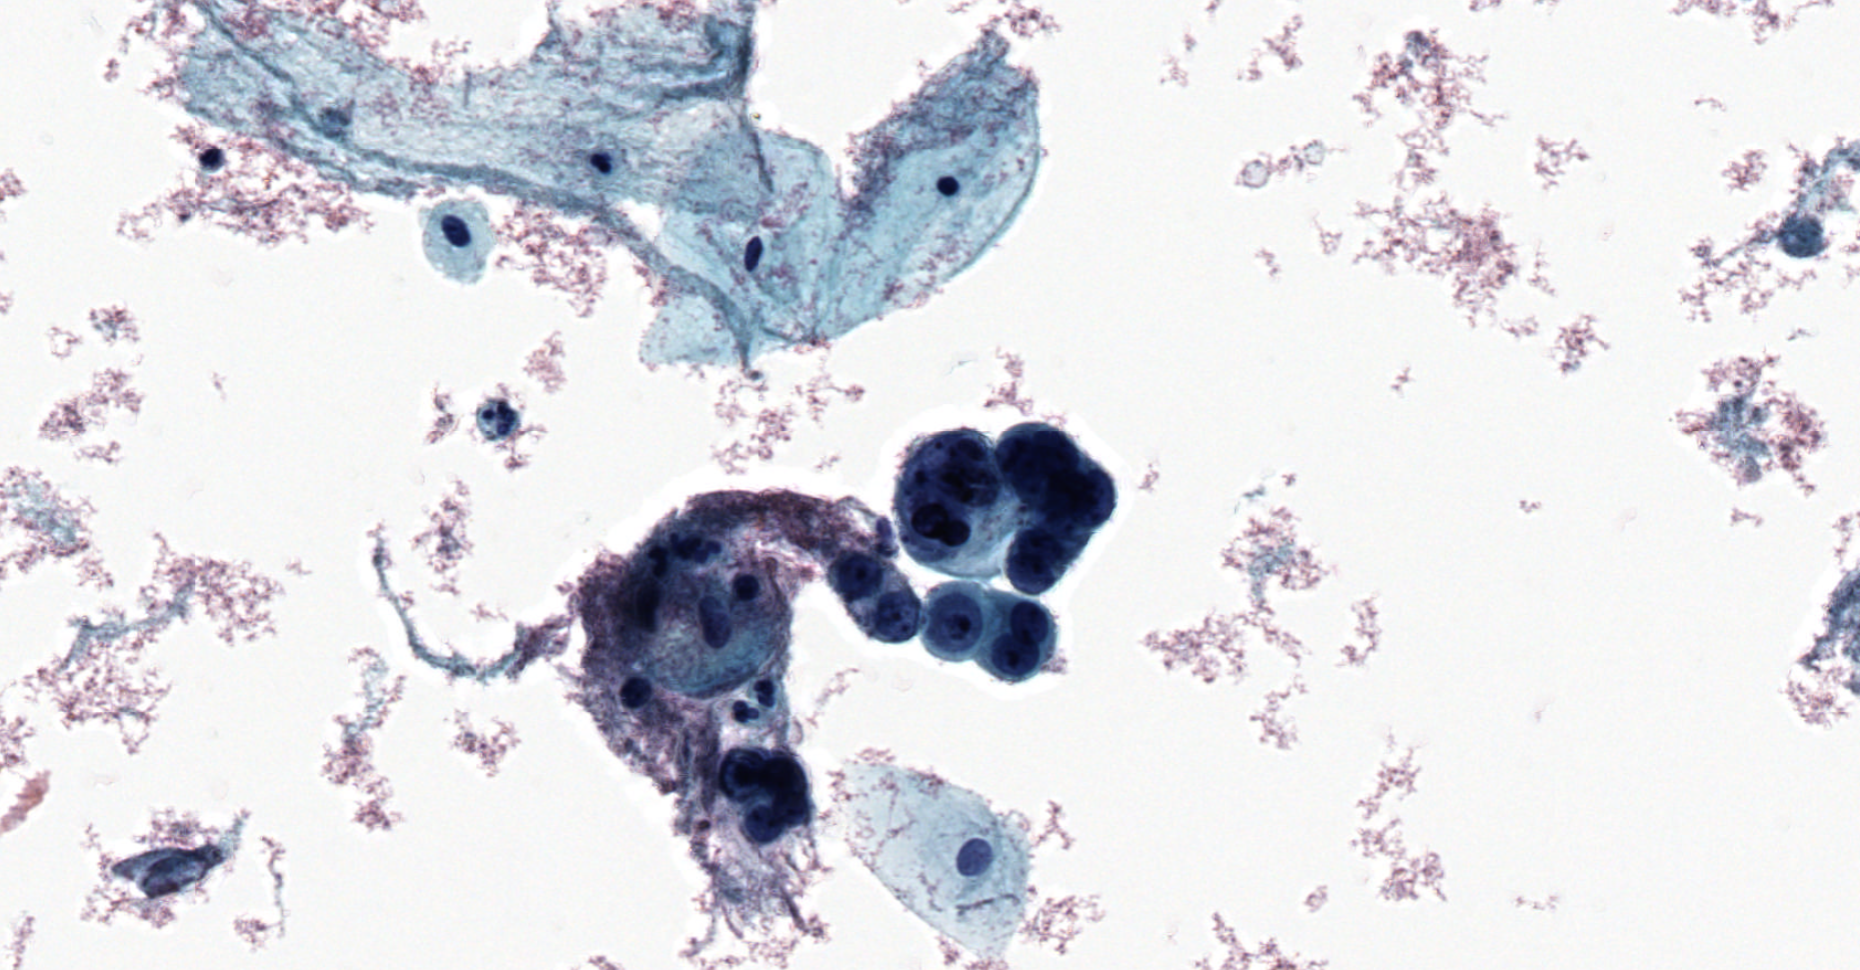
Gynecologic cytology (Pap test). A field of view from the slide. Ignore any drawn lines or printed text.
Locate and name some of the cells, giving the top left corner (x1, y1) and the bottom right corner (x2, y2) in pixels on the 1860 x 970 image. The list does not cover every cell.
- x1=395, y1=169, x2=509, y2=302: squamous metaplasia
- x1=522, y1=405, x2=1213, y2=941: endocervical adenocarcinoma
- x1=540, y1=0, x2=1195, y2=372: superficial squamous cell(s)